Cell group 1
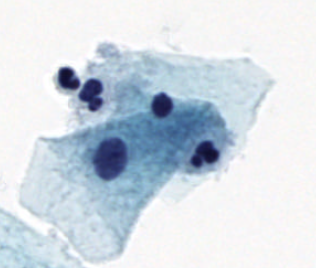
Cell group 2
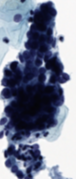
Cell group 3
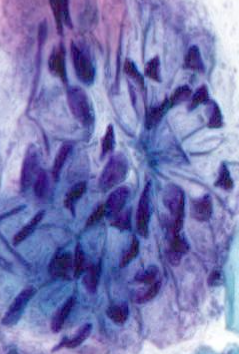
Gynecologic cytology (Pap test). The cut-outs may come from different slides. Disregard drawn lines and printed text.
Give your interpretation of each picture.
Cell group 1: intermediate squamous cell(s)
Cell group 2: atypical squamous cells, cannot exclude HSIL (ASC-H)
Cell group 3: endocervical glandular cell(s)